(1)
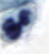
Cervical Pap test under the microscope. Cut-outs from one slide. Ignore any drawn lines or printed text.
Polymorphonuclear neutrophil(s).
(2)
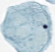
Seen here: superficial squamous cell(s) (category: normal cellular component).
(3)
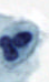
Interpretation: polymorphonuclear neutrophil(s).
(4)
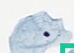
This shows superficial squamous cell(s).
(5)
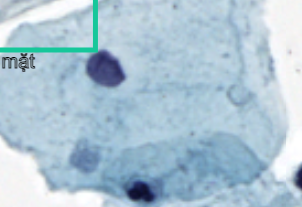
This shows intermediate squamous cell(s).
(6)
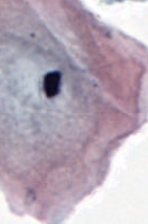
Read as superficial squamous cell(s).